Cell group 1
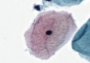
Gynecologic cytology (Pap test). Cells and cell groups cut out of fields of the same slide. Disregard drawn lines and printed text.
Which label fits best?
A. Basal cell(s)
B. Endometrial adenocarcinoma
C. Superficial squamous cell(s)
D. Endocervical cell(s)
C. Superficial squamous cell(s)
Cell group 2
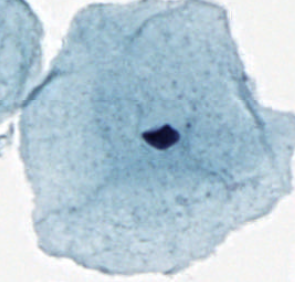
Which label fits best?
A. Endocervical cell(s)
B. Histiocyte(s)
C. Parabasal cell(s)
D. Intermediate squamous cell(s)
D. Intermediate squamous cell(s)
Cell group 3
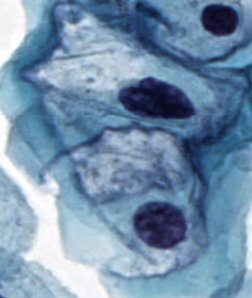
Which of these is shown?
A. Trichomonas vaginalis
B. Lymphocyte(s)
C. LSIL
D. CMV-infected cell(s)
C. LSIL